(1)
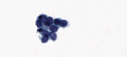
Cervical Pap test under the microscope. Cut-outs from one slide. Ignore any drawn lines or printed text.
Seen here: HSIL (category: epithelial cell abnormality, squamous).
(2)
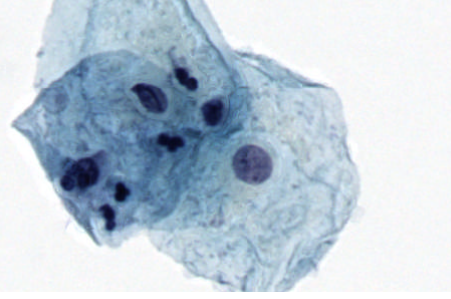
This shows intermediate squamous cell(s).
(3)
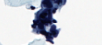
Seen here: HSIL (category: epithelial cell abnormality, squamous).
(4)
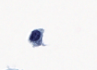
Read as neutrophil(s).